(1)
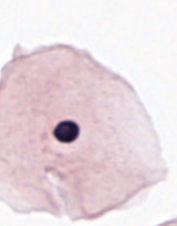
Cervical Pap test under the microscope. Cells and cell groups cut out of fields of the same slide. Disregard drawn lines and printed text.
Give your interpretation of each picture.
The finding here is superficial squamous cell(s).
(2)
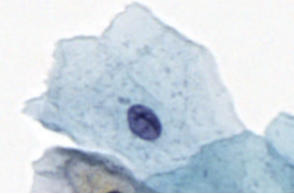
Interpretation: intermediate squamous cell(s).
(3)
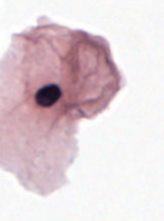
Seen here: superficial squamous cell(s) (category: normal cellular component).